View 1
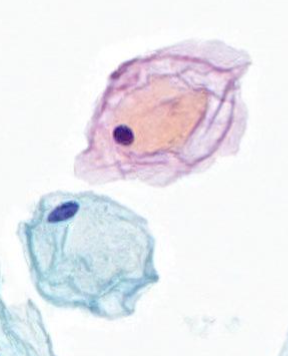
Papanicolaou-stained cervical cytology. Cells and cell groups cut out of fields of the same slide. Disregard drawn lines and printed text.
Superficial squamous cell(s). Category: normal cellular component.
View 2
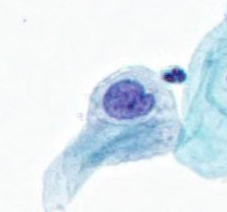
This shows atypical squamous cells, cannot exclude HSIL (ASC-H).
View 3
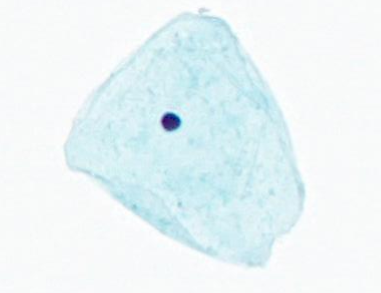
Read as superficial squamous cell(s).
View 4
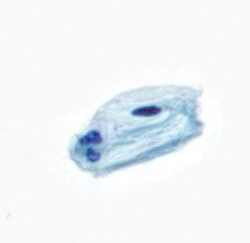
Seen here: superficial squamous cell(s) (category: normal cellular component).
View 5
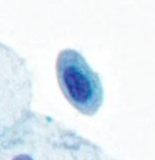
The finding here is atypical squamous cells, cannot exclude HSIL (ASC-H).